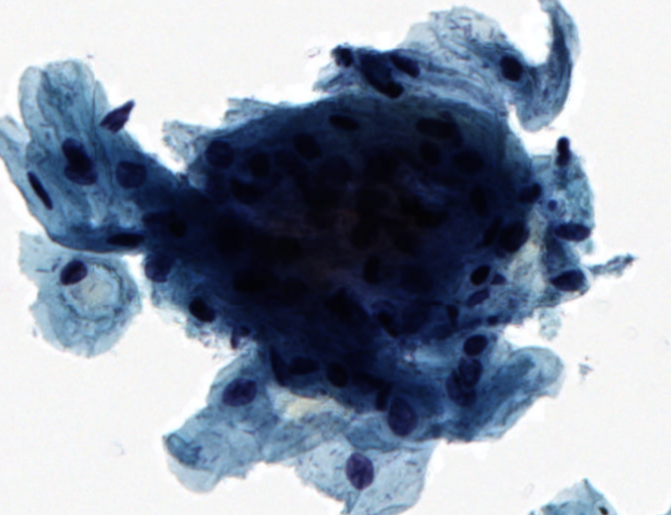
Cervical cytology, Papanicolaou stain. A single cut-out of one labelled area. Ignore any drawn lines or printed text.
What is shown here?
Read as squamous cell(s) with repair.